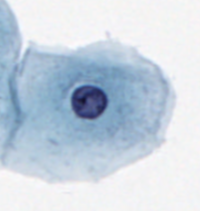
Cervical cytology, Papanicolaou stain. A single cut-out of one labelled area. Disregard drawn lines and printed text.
Finding: intermediate squamous cell(s)
Category: normal cellular component